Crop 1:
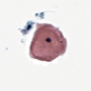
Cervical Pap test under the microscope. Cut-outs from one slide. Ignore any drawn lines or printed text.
{"finding": "superficial squamous cell(s)", "category": "normal cellular component"}
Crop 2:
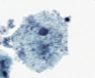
{"finding": "intermediate squamous cell(s)", "category": "normal cellular component"}
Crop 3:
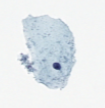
{"finding": "superficial squamous cell(s)", "category": "normal cellular component"}
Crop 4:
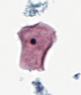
{"finding": "superficial squamous cell(s)", "category": "normal cellular component"}